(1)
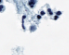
Gynecologic cytology (Pap test).
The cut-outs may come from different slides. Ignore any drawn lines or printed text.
Interpretation: Trichomonas vaginalis.
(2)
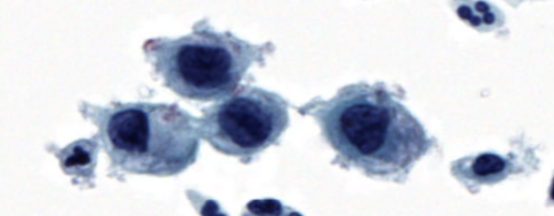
Read as atypical squamous cells, cannot exclude HSIL (ASC-H).